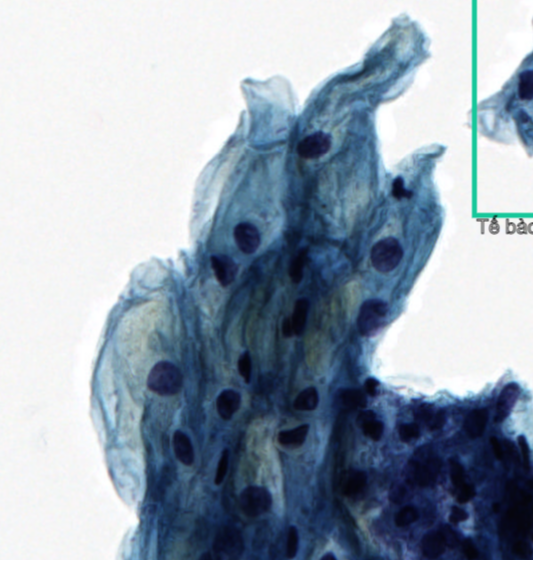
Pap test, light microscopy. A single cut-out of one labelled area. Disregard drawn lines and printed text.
Interpretation: intermediate squamous cell(s).